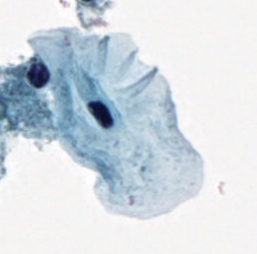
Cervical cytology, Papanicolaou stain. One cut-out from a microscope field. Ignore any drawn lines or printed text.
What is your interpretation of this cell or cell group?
Interpretation: intermediate squamous cell(s).